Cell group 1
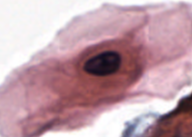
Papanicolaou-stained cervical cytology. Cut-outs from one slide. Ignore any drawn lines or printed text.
Seen here: superficial squamous cell(s) (category: normal cellular component).
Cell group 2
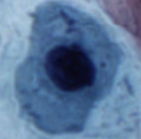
Intermediate squamous cell(s).
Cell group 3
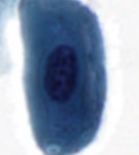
This shows squamous metaplasia.
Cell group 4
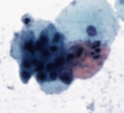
This shows endocervical glandular cell(s).
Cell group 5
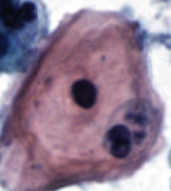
Interpretation: superficial squamous cell(s).